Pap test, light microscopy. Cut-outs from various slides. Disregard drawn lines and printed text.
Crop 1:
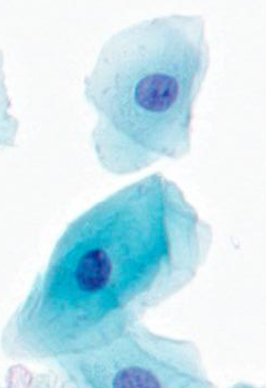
Interpretation: intermediate squamous cell(s).
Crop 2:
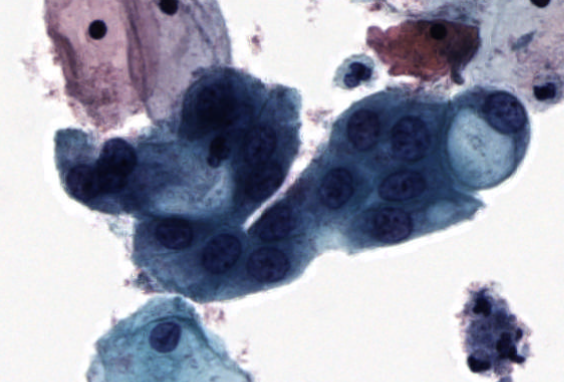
The finding here is endocervical cell(s).
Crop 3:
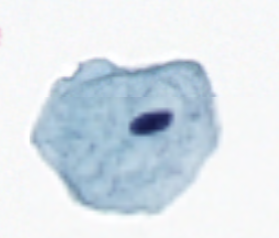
Read as intermediate squamous cell(s).